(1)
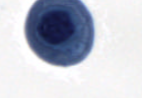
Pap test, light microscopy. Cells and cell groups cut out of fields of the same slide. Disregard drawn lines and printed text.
{"finding": "parabasal cell(s)", "category": "normal cellular component"}
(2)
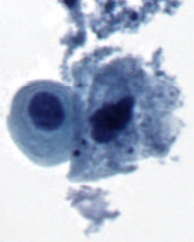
{"finding": "ASC-H", "category": "epithelial cell abnormality, squamous"}
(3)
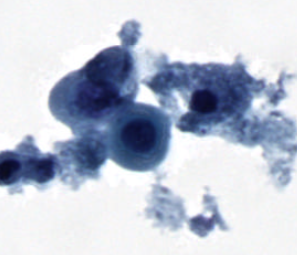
{"finding": "parabasal cell(s)", "category": "normal cellular component"}